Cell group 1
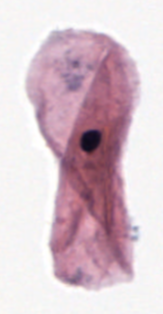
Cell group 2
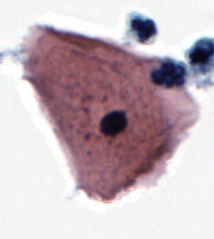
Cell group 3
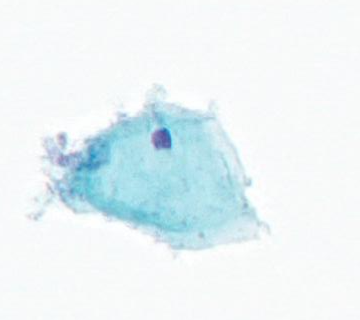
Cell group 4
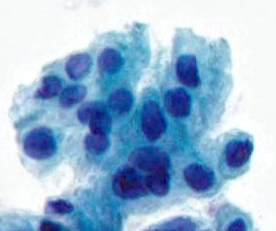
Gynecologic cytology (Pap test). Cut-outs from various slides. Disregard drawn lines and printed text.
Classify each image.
Cell group 1: superficial squamous cell(s)
Cell group 2: superficial squamous cell(s)
Cell group 3: superficial squamous cell(s)
Cell group 4: atypical glandular cells, favor neoplastic